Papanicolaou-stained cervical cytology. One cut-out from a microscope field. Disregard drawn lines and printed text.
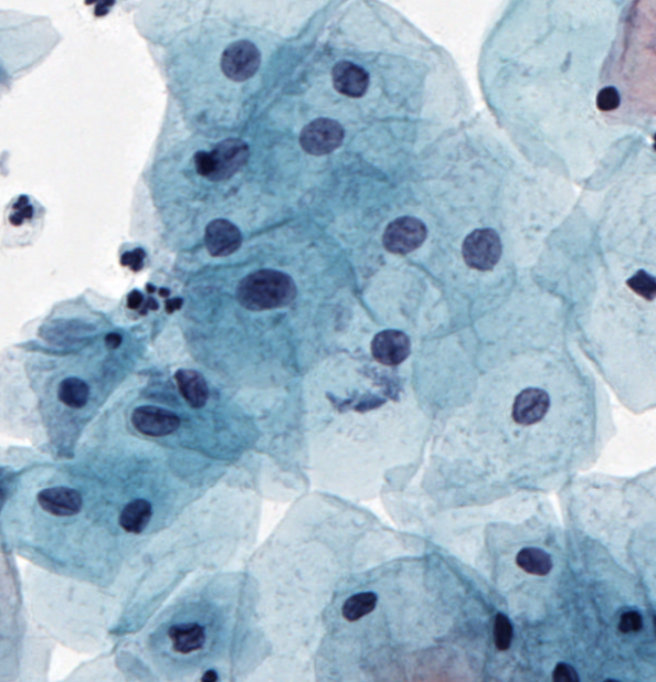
{"finding": "intermediate squamous cell(s)", "category": "normal cellular component"}